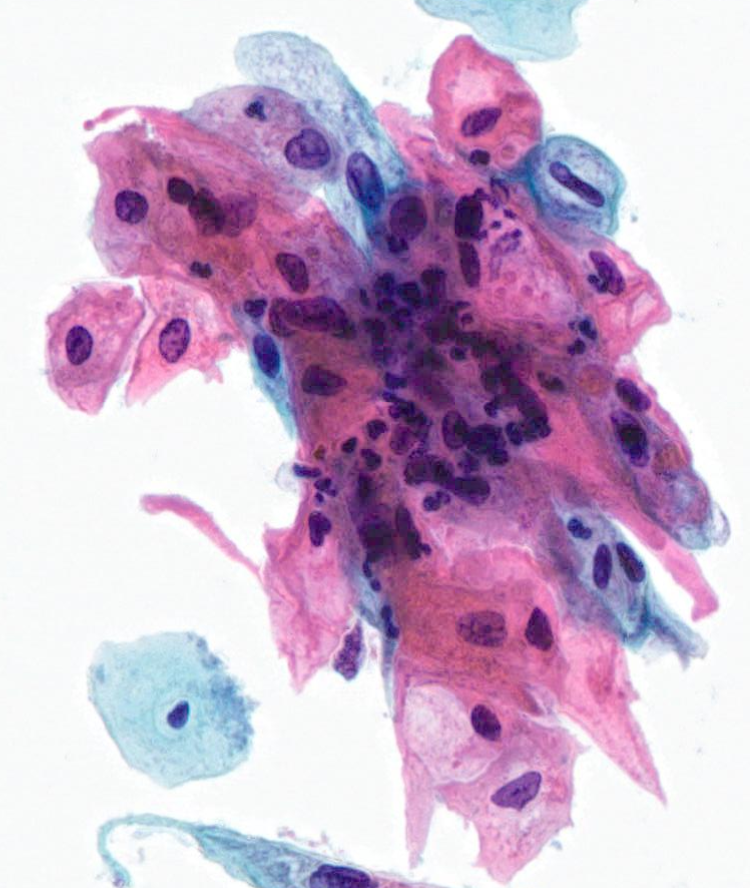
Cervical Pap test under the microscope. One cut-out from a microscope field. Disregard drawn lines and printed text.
Low-grade squamous intraepithelial lesion (LSIL).